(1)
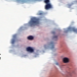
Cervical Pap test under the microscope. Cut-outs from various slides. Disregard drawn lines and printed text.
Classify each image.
Read as shift in flora suggestive of bacterial vaginosis.
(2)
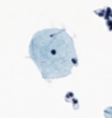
The finding here is superficial squamous cell(s).
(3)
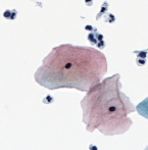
Interpretation: superficial squamous cell(s).
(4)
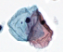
Superficial squamous cell(s). Category: normal cellular component.
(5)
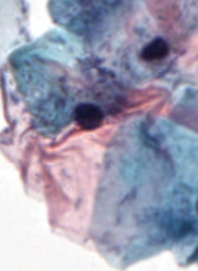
Read as superficial squamous cell(s).
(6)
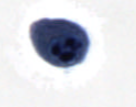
The finding here is basal cell(s).